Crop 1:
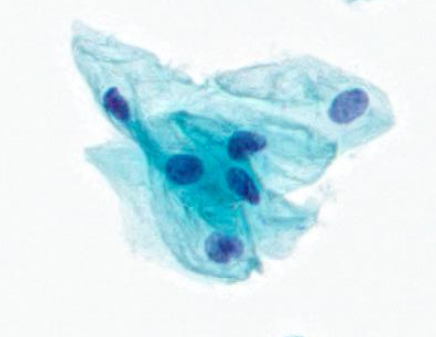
Gynecologic cytology (Pap test).
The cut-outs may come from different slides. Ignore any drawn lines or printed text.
Interpretation: intermediate squamous cell(s).
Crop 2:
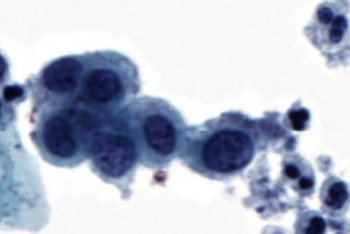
This shows ASC-H.
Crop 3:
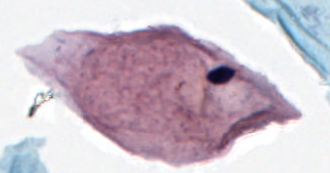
Read as keratotic change.
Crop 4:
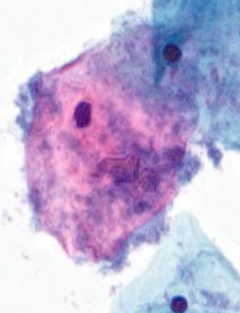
The finding here is shift in flora suggestive of bacterial vaginosis.
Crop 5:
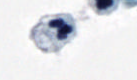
This shows polymorphonuclear neutrophil(s).
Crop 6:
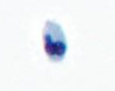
Read as polymorphonuclear neutrophil(s).
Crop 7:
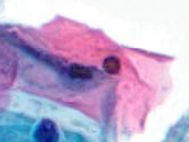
This shows superficial squamous cell(s).
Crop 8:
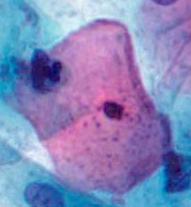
Superficial squamous cell(s).